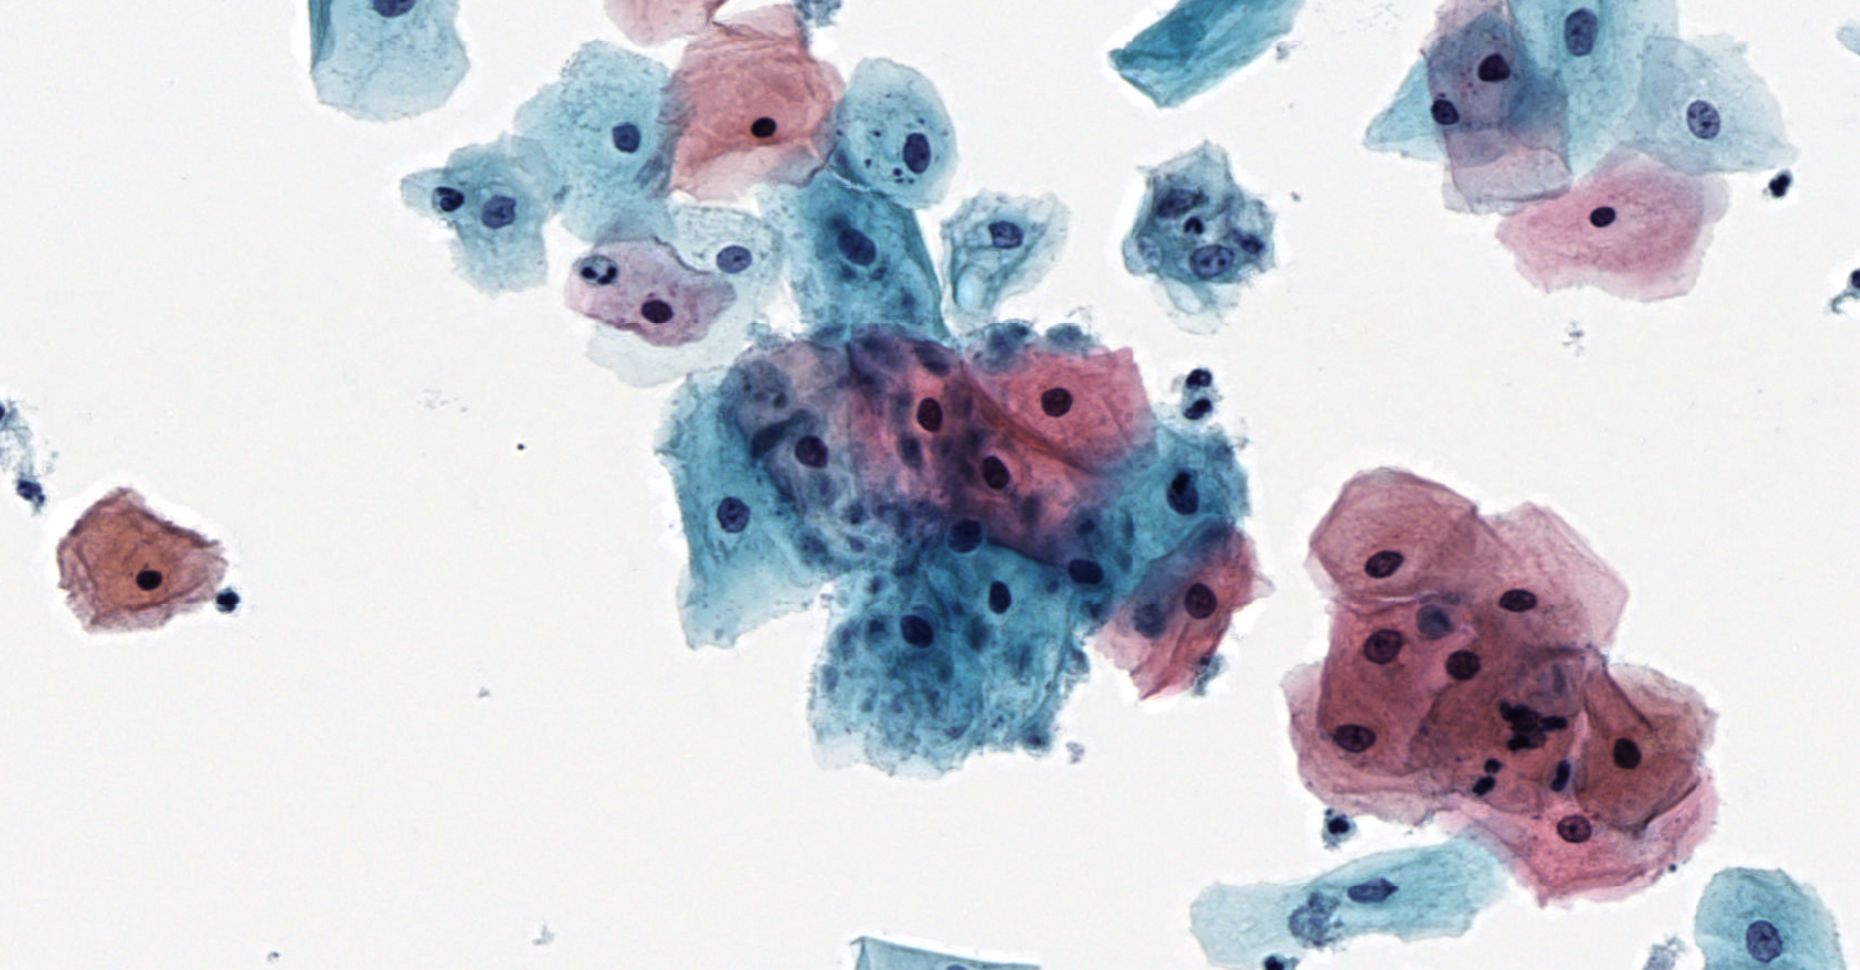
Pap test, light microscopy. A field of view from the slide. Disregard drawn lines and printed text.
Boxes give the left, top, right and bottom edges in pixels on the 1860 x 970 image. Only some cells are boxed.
1. Intermediate squamous cell(s): left=509, top=106, right=1303, bottom=807